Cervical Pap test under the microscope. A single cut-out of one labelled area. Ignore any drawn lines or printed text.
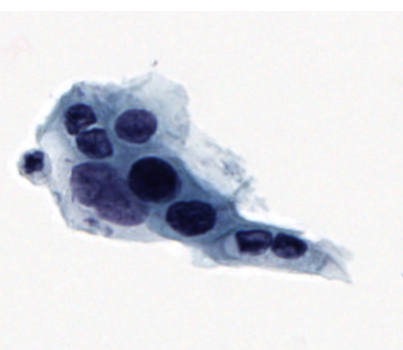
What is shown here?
ASC-H.